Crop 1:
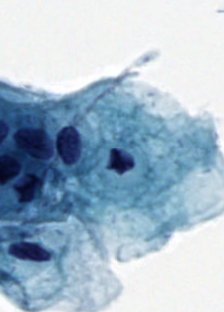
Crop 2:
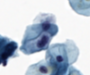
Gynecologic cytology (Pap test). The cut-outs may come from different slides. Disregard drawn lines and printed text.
{"crop_1": "Candida spp.", "crop_2": "LSIL"}